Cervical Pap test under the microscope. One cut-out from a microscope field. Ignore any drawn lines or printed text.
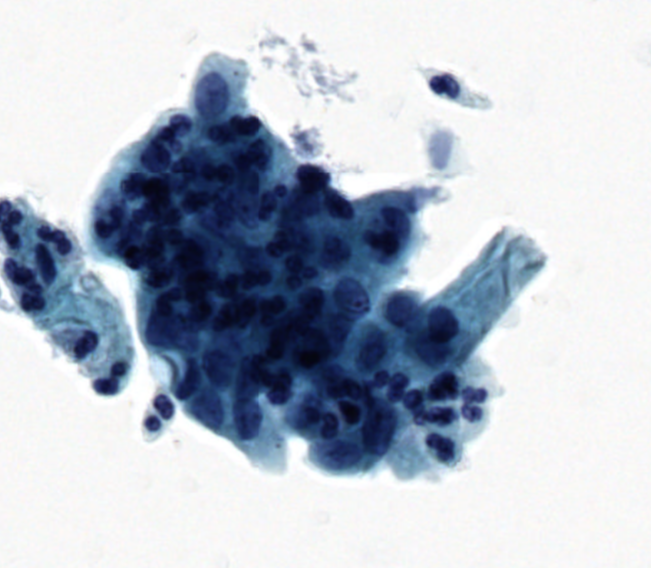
Read as neutrophil(s).